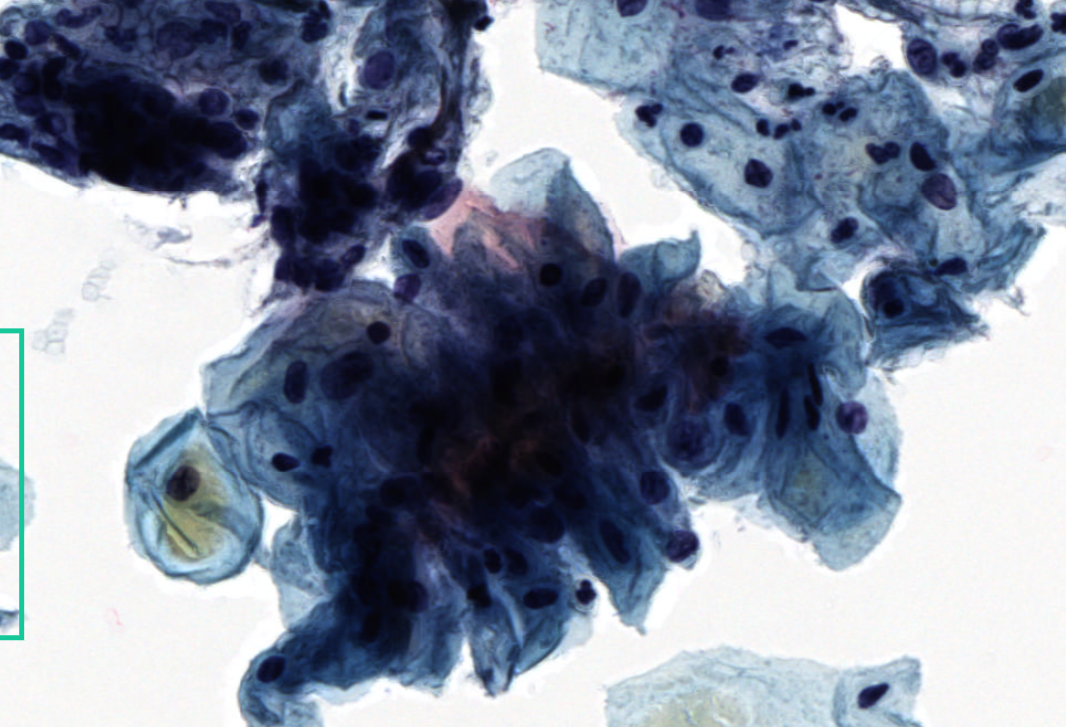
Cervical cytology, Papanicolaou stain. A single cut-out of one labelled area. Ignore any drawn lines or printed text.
Finding: intermediate squamous cell(s)
Category: normal cellular component